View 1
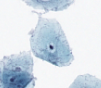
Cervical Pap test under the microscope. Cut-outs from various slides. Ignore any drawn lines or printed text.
The finding here is squamous cell(s) with a perinuclear halo.
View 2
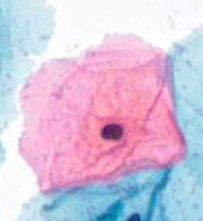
The finding here is superficial squamous cell(s).
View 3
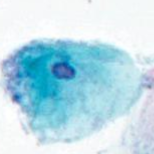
The finding here is intermediate squamous cell(s).
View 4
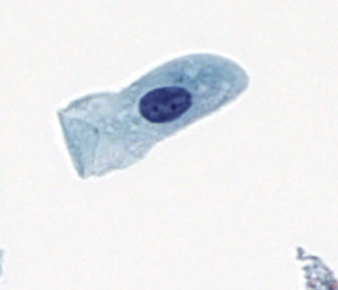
Interpretation: parabasal cell(s).
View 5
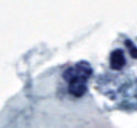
This shows polymorphonuclear neutrophil(s).
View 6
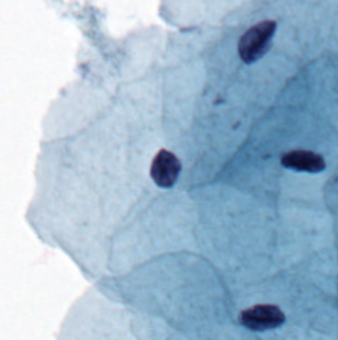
The finding here is intermediate squamous cell(s).
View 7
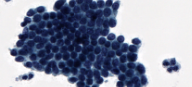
Interpretation: endocervical cell(s).
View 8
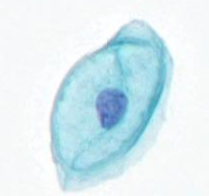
The finding here is intermediate squamous cell(s).